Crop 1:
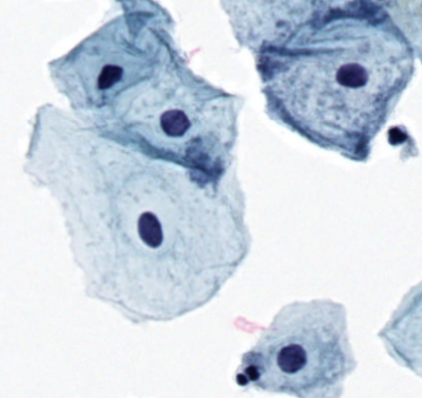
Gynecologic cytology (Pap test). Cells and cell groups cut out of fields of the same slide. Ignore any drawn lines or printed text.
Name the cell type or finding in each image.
Read as intermediate squamous cell(s).
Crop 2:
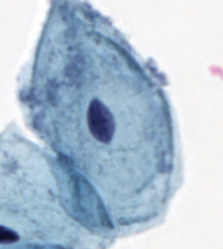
Read as intermediate squamous cell(s).
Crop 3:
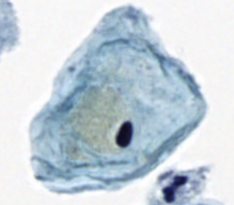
Seen here: superficial squamous cell(s) (category: normal cellular component).
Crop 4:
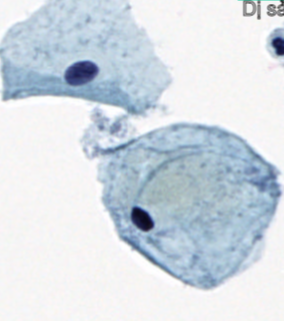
Superficial squamous cell(s).
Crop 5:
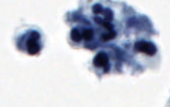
Polymorphonuclear neutrophil(s).
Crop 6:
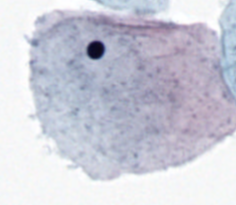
Read as superficial squamous cell(s).
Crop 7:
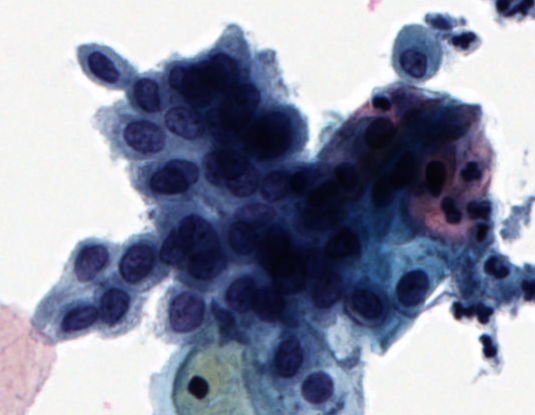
Read as ASC-H.
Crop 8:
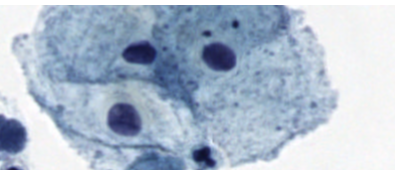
The finding here is intermediate squamous cell(s).